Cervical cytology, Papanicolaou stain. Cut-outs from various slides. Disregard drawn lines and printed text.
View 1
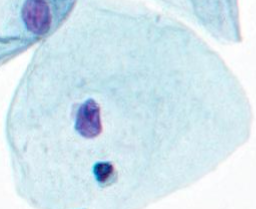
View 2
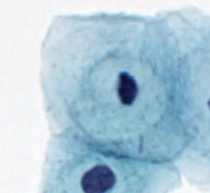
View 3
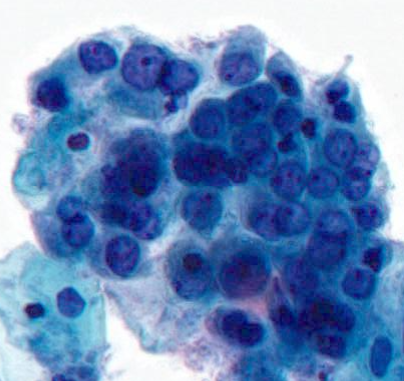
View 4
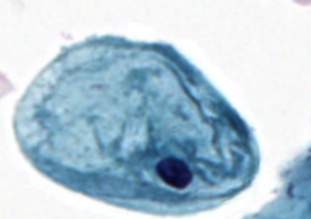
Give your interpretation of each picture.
View 1: intermediate squamous cell(s)
View 2: superficial squamous cell(s)
View 3: endocervical glandular cell(s)
View 4: superficial squamous cell(s)